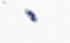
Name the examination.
Pap test, light microscopy.
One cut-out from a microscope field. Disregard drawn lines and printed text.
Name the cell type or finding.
The finding here is neutrophil(s).